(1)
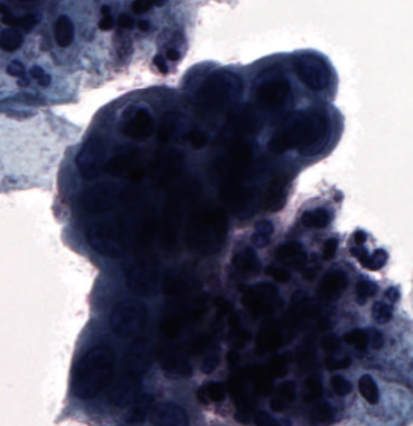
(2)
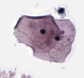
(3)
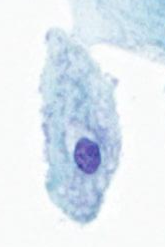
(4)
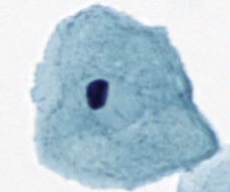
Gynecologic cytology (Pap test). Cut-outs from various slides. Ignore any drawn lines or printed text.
Image 1: squamous metaplasia
Image 2: superficial squamous cell(s)
Image 3: Gardnerella vaginalis
Image 4: superficial squamous cell(s)